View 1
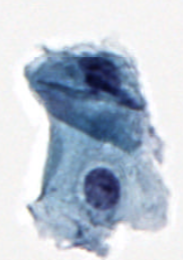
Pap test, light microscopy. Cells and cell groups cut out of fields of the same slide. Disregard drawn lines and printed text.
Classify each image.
Read as intermediate squamous cell(s).
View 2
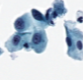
The finding here is atypical squamous cells of undetermined significance (ASC-US).
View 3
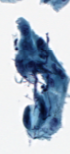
Atypical squamous cells of undetermined significance (ASC-US).
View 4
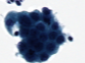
This shows squamous cell(s) with repair.
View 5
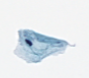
This shows superficial squamous cell(s).